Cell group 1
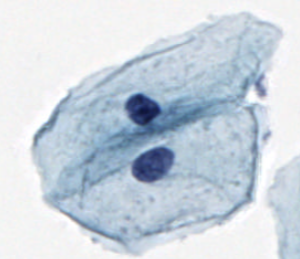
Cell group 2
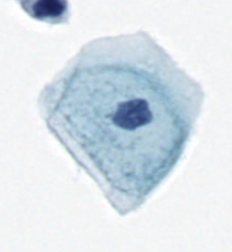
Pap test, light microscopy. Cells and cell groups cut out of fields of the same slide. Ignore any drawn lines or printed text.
{"cell_group_1": "intermediate squamous cell(s)", "cell_group_2": "intermediate squamous cell(s)"}